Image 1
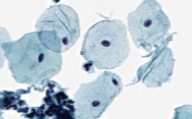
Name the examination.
Cervical Pap test under the microscope.
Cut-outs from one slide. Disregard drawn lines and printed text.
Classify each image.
Interpretation: intermediate squamous cell(s).
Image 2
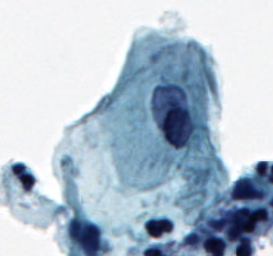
Intermediate squamous cell(s).
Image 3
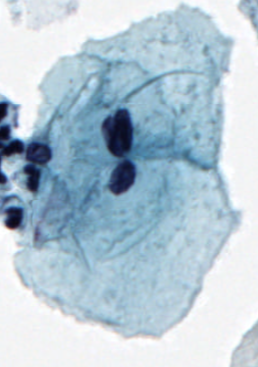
Read as intermediate squamous cell(s).
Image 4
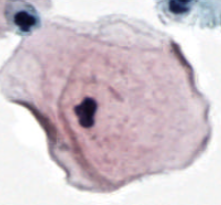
Superficial squamous cell(s). Category: normal cellular component.
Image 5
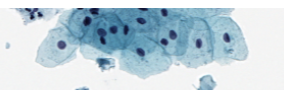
Intermediate squamous cell(s).